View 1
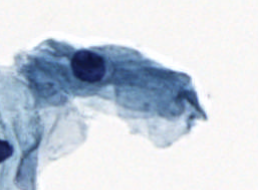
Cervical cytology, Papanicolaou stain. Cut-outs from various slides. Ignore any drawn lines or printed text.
Read as intermediate squamous cell(s).
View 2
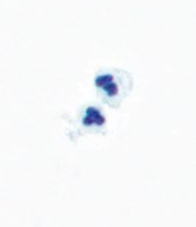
This shows neutrophil(s).
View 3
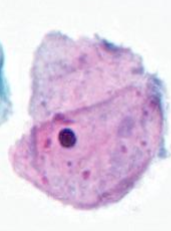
This shows superficial squamous cell(s).
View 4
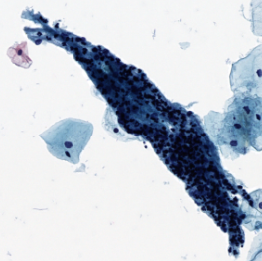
Read as endocervical glandular cell(s).
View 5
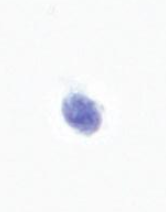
Interpretation: Trichomonas vaginalis.
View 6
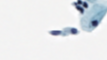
Interpretation: endocervical glandular cell(s).
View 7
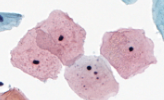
The finding here is superficial squamous cell(s).
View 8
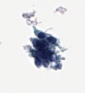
Interpretation: HSIL.